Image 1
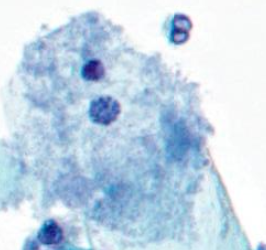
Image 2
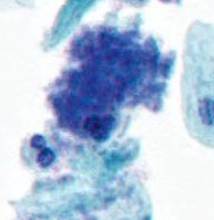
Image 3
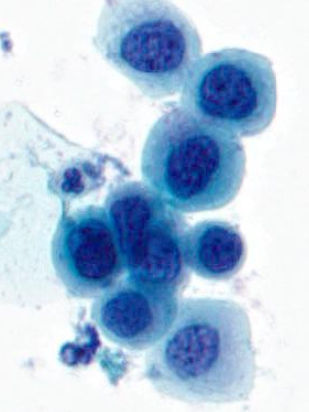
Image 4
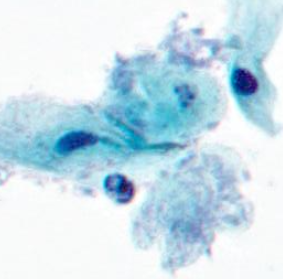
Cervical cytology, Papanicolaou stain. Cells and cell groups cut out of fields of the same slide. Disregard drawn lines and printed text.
{"image_1": "Gardnerella vaginalis", "image_2": "Gardnerella vaginalis", "image_3": "HSIL", "image_4": "superficial squamous cell(s)"}